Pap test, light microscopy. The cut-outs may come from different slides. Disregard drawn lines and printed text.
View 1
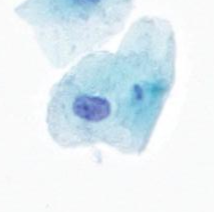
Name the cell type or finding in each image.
Interpretation: intermediate squamous cell(s).
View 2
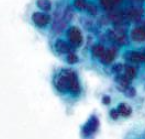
Polymorphonuclear neutrophil(s).
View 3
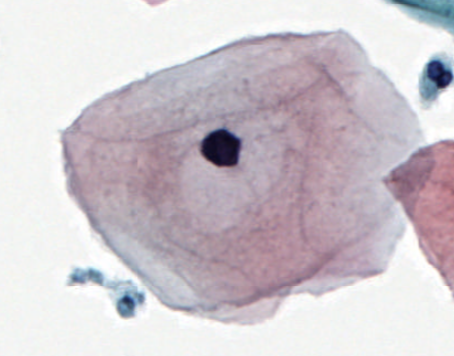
This shows intermediate squamous cell(s).
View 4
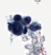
HSIL. Category: epithelial cell abnormality, squamous.